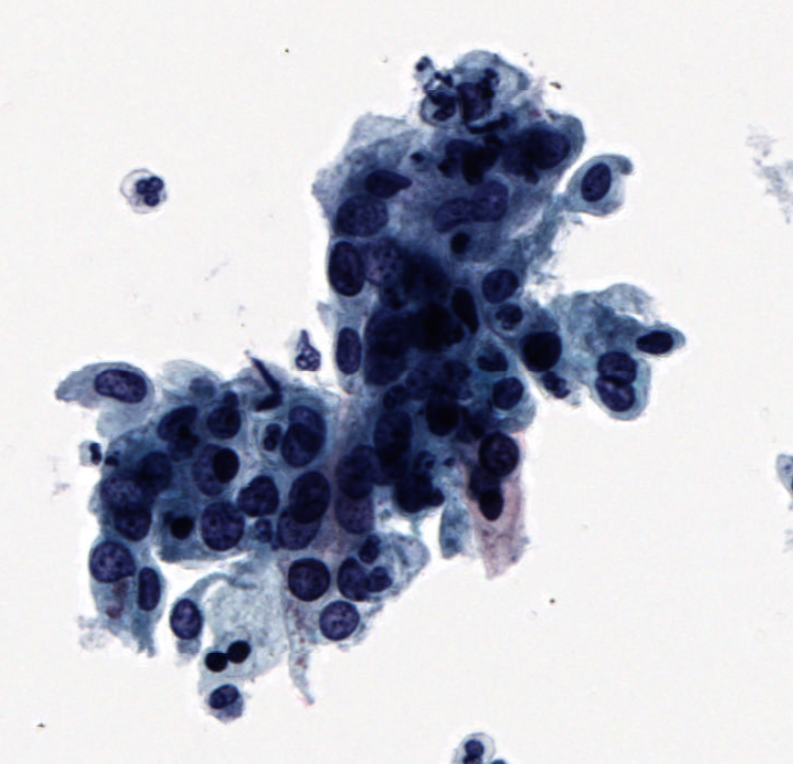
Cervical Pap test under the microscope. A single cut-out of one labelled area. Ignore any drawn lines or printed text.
{"finding": "HSIL", "category": "epithelial cell abnormality, squamous"}